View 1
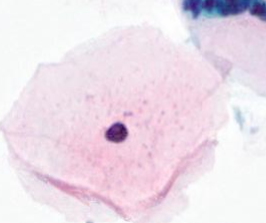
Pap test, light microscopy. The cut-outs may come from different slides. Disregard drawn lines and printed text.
Finding: superficial squamous cell(s)
Category: normal cellular component
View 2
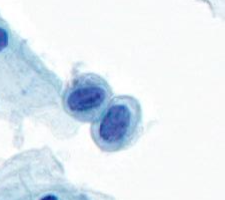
Finding: ASC-H
Category: epithelial cell abnormality, squamous
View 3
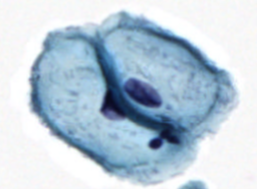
Finding: intermediate squamous cell(s)
Category: normal cellular component
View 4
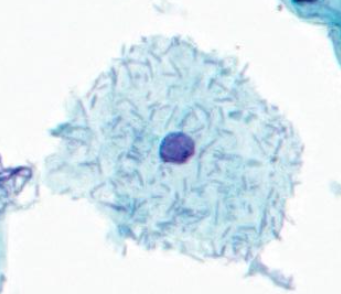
Finding: superficial squamous cell(s)
Category: normal cellular component